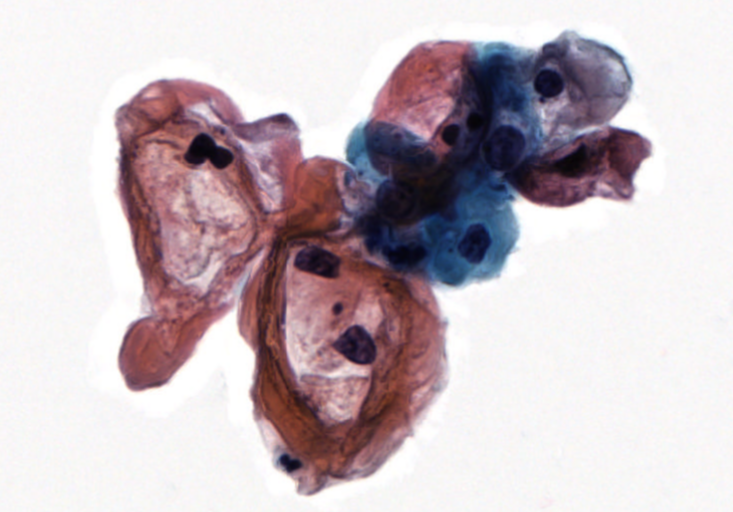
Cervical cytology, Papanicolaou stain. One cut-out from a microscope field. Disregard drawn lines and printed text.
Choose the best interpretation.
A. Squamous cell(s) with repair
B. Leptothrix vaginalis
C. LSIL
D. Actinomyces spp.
C. LSIL